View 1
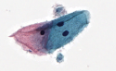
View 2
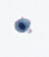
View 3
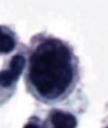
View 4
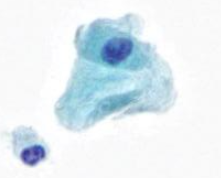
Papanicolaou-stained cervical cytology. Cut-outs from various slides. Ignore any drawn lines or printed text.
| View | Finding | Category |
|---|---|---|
| 1 | superficial squamous cell(s) | normal cellular component |
| 2 | basal cell(s) | normal cellular component |
| 3 | cell(s) infected with herpes simplex virus (HSV) | organism |
| 4 | atypical squamous cells of undetermined significance (ASC-US) | epithelial cell abnormality, squamous |